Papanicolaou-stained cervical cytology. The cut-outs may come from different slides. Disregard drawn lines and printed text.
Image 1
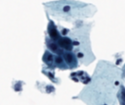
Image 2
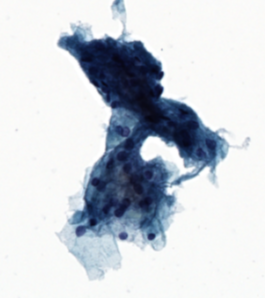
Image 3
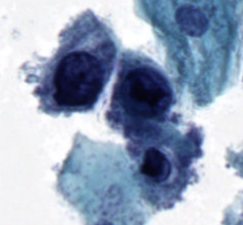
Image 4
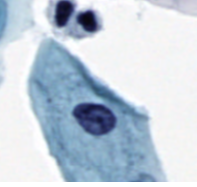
Image 1: atypical squamous cells, cannot exclude HSIL (ASC-H)
Image 2: Gardnerella vaginalis
Image 3: atypical squamous cells, cannot exclude HSIL (ASC-H)
Image 4: intermediate squamous cell(s)